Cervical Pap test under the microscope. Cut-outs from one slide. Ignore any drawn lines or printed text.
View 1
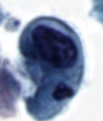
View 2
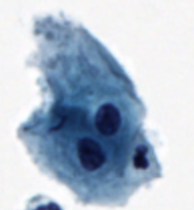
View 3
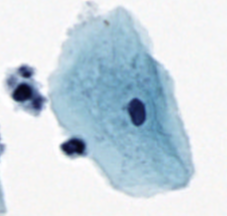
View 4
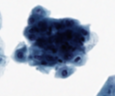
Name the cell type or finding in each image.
View 1: ASC-US
View 2: intermediate squamous cell(s)
View 3: superficial squamous cell(s)
View 4: squamous cell(s) with repair